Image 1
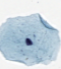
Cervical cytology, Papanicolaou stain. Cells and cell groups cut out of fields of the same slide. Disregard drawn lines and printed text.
Superficial squamous cell(s).
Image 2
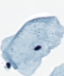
Read as superficial squamous cell(s).
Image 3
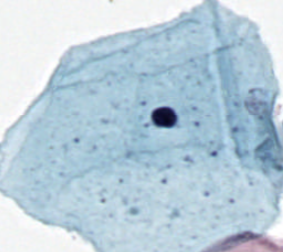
Superficial squamous cell(s). Category: normal cellular component.